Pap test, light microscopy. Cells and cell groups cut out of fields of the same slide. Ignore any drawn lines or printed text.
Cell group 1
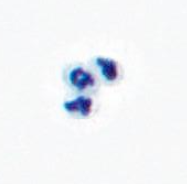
Finding: neutrophil(s)
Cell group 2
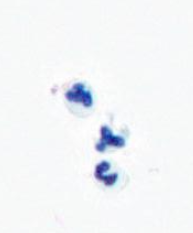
Finding: neutrophil(s)
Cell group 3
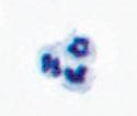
Finding: neutrophil(s)